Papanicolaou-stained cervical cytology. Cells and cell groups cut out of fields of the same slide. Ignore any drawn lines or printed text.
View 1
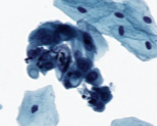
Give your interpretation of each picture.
ASC-H.
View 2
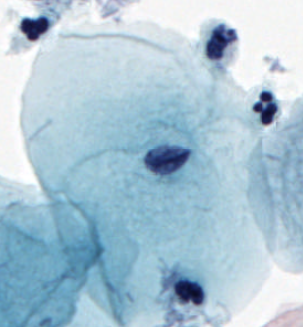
Interpretation: intermediate squamous cell(s).
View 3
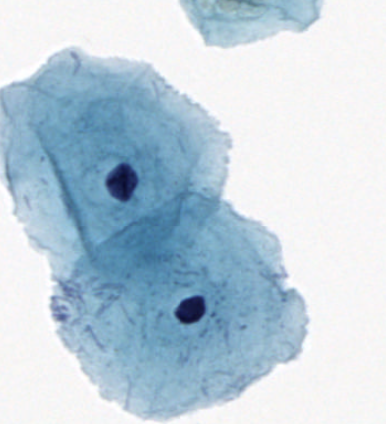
Intermediate squamous cell(s).
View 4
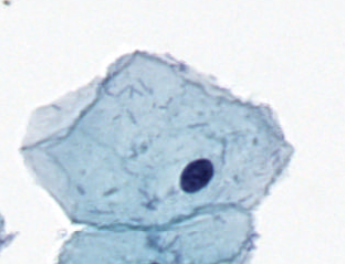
The finding here is intermediate squamous cell(s).
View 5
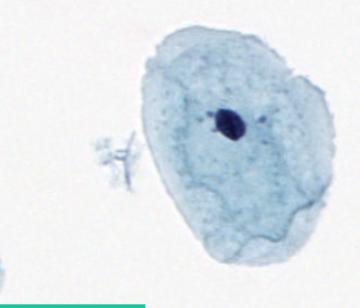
The finding here is intermediate squamous cell(s).